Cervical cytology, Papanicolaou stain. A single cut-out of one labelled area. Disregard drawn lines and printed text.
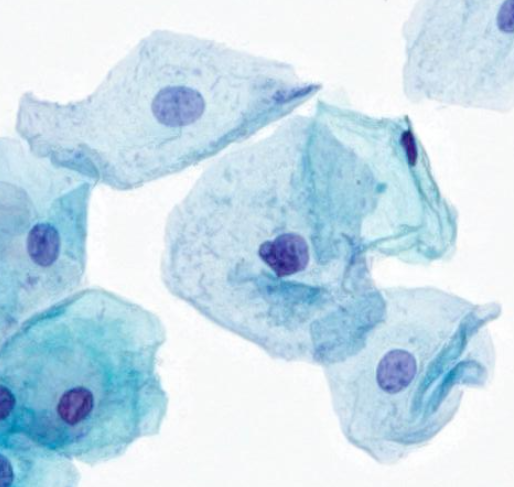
Intermediate squamous cell(s). Category: normal cellular component.